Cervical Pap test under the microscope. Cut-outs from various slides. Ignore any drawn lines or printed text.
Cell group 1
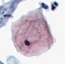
Finding: superficial squamous cell(s)
Category: normal cellular component
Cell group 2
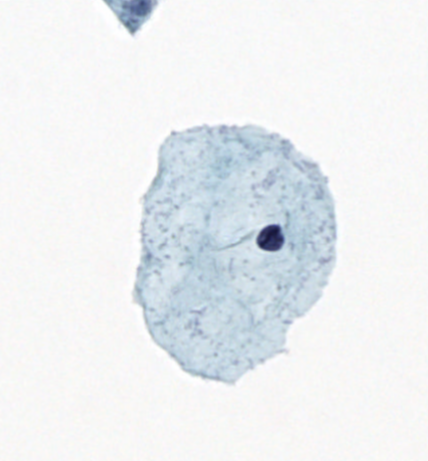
Finding: intermediate squamous cell(s)
Category: normal cellular component
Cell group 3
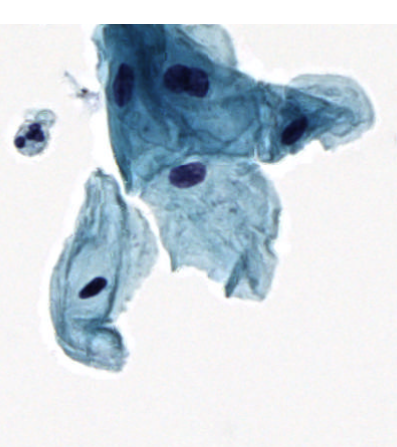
Finding: intermediate squamous cell(s)
Category: normal cellular component
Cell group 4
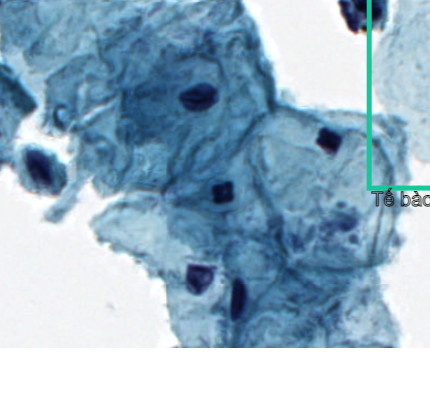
Finding: intermediate squamous cell(s)
Category: normal cellular component
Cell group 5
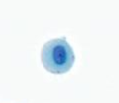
Finding: parabasal cell(s)
Category: normal cellular component